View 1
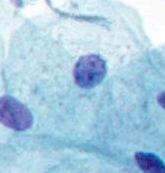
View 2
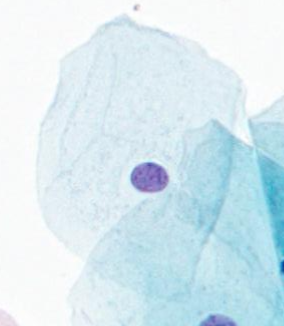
Papanicolaou-stained cervical cytology.
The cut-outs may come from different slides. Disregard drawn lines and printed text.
View 1: intermediate squamous cell(s)
View 2: intermediate squamous cell(s)